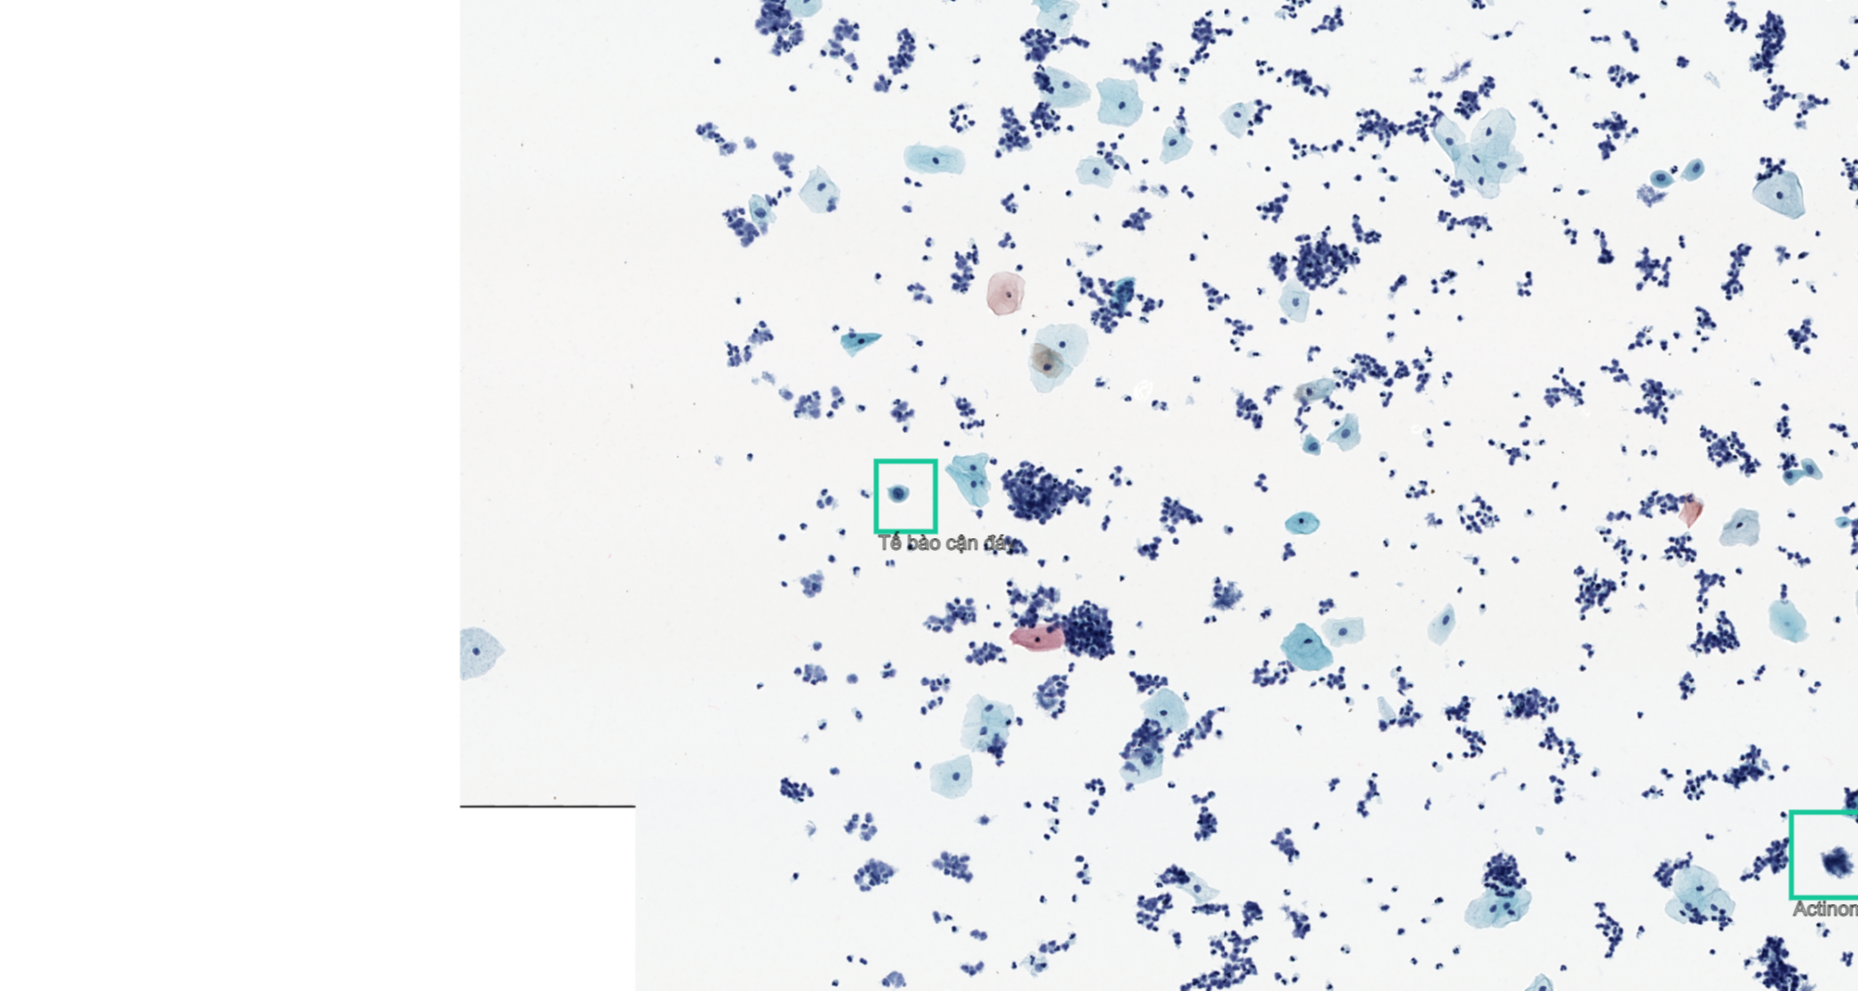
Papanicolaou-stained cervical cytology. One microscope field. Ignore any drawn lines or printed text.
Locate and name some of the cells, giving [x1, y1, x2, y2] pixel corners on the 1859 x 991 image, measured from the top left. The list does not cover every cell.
- [1035, 588, 1138, 671]: polymorphonuclear neutrophil(s)
- [1280, 215, 1376, 304]: polymorphonuclear neutrophil(s)
- [1638, 146, 1716, 205]: squamous metaplasia
- [1792, 813, 1859, 898]: bacteria morphologically consistent with Actinomyces spp.